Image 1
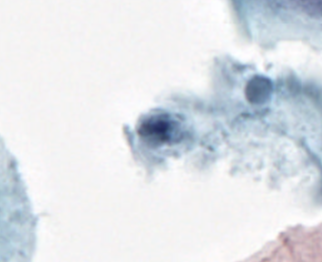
Cervical cytology, Papanicolaou stain.
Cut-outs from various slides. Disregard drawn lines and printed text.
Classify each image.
Trichomonas vaginalis. Category: organism.
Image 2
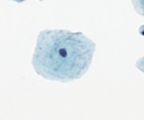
Superficial squamous cell(s). Category: normal cellular component.